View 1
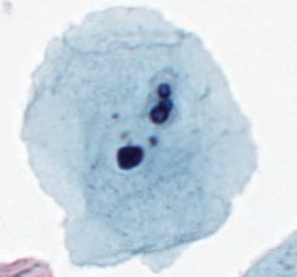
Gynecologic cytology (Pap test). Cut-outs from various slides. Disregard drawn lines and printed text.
Superficial squamous cell(s). Category: normal cellular component.
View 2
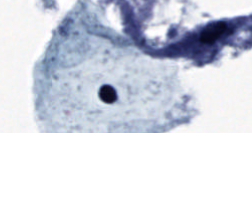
Superficial squamous cell(s). Category: normal cellular component.
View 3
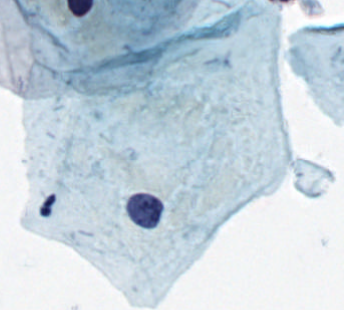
Intermediate squamous cell(s).
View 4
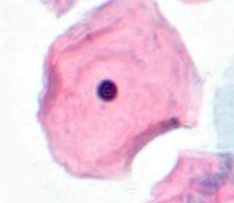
This shows superficial squamous cell(s).
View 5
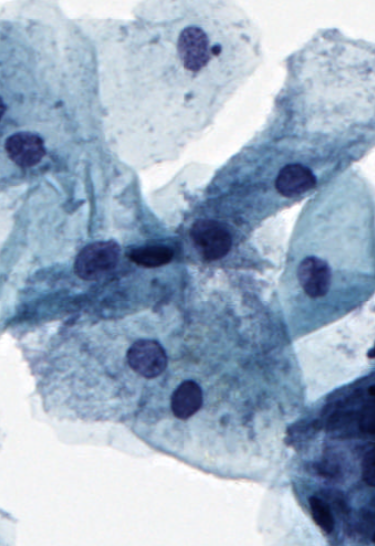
Read as Gardnerella vaginalis (shift in flora suggestive of bacterial vaginosis).
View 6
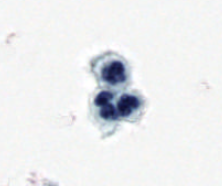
Read as polymorphonuclear neutrophil(s).
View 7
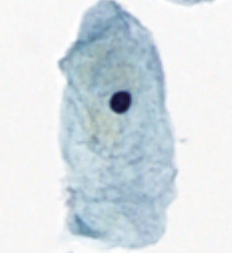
Superficial squamous cell(s). Category: normal cellular component.
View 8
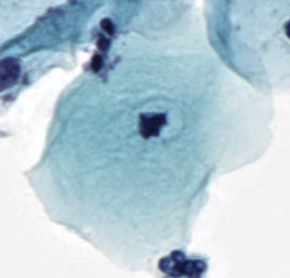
The finding here is superficial squamous cell(s).